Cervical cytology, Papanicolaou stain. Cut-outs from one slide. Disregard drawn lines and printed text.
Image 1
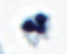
Finding: neutrophil(s)
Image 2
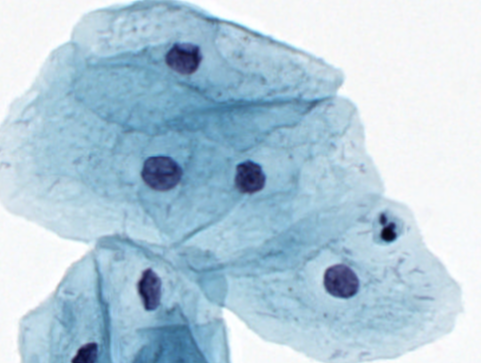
Finding: intermediate squamous cell(s)
Category: normal cellular component
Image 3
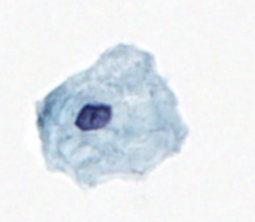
Finding: intermediate squamous cell(s)
Category: normal cellular component
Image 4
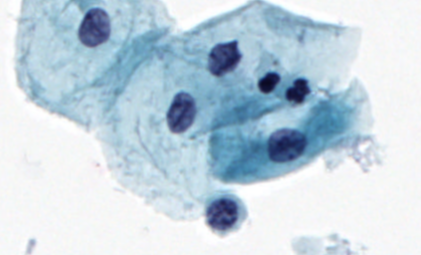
Finding: intermediate squamous cell(s)
Category: normal cellular component
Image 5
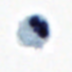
Finding: neutrophil(s)